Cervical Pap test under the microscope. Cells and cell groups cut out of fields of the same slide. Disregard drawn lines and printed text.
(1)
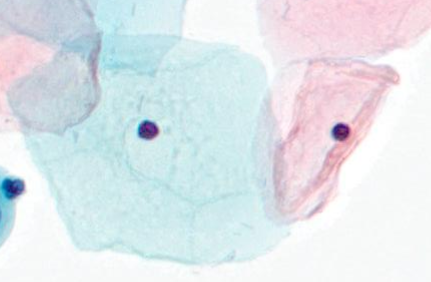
{"finding": "superficial squamous cell(s)", "category": "normal cellular component"}
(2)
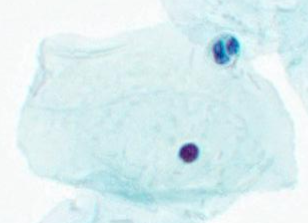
{"finding": "superficial squamous cell(s)", "category": "normal cellular component"}
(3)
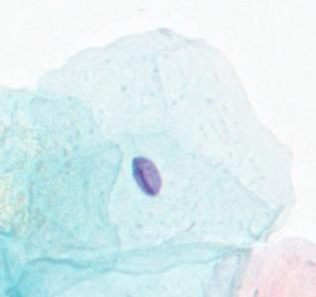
{"finding": "intermediate squamous cell(s)", "category": "normal cellular component"}
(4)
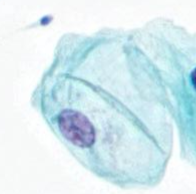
{"finding": "parabasal cell(s)", "category": "normal cellular component"}